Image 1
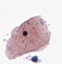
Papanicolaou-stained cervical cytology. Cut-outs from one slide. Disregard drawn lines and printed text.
{"finding": "superficial squamous cell(s)", "category": "normal cellular component"}
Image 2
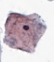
{"finding": "superficial squamous cell(s)", "category": "normal cellular component"}
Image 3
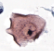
{"finding": "superficial squamous cell(s)", "category": "normal cellular component"}
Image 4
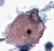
{"finding": "superficial squamous cell(s)", "category": "normal cellular component"}
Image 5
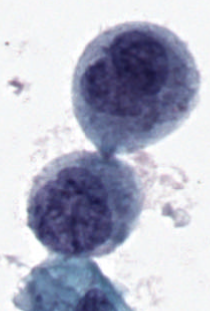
{"finding": "ASC-H", "category": "epithelial cell abnormality, squamous"}
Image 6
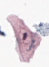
{"finding": "superficial squamous cell(s)", "category": "normal cellular component"}
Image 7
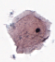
{"finding": "superficial squamous cell(s)", "category": "normal cellular component"}
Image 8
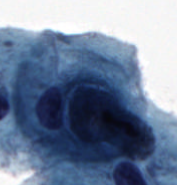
{"finding": "ASC-US", "category": "epithelial cell abnormality, squamous"}